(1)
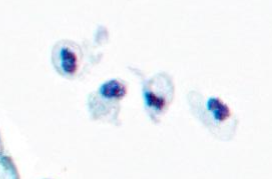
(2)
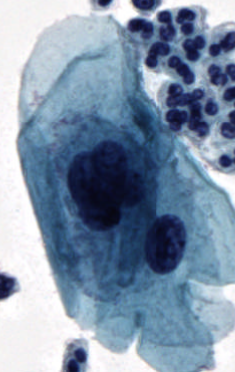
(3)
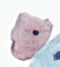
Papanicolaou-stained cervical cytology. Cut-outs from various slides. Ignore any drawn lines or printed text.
Image 1: neutrophil(s)
Image 2: LSIL
Image 3: superficial squamous cell(s)